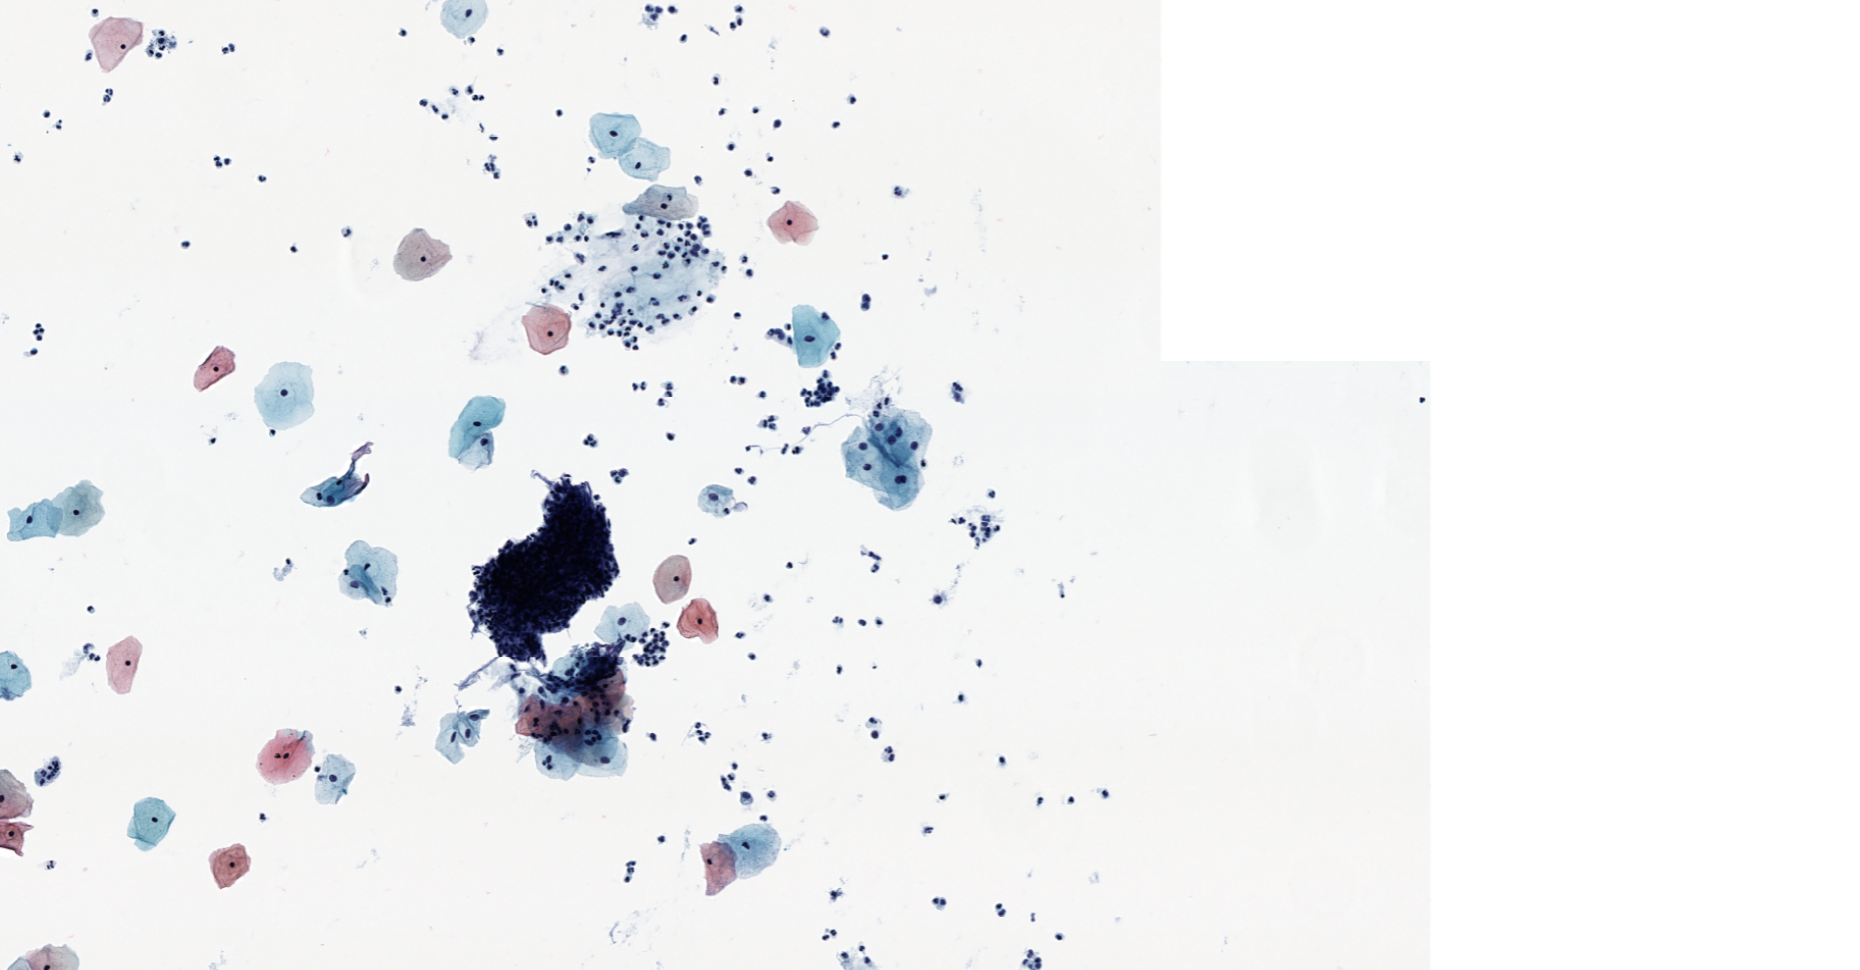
Papanicolaou-stained cervical cytology.
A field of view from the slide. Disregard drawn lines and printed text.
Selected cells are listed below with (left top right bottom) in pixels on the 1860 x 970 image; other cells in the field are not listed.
- (791 372 1023 543): intermediate squamous cell(s)